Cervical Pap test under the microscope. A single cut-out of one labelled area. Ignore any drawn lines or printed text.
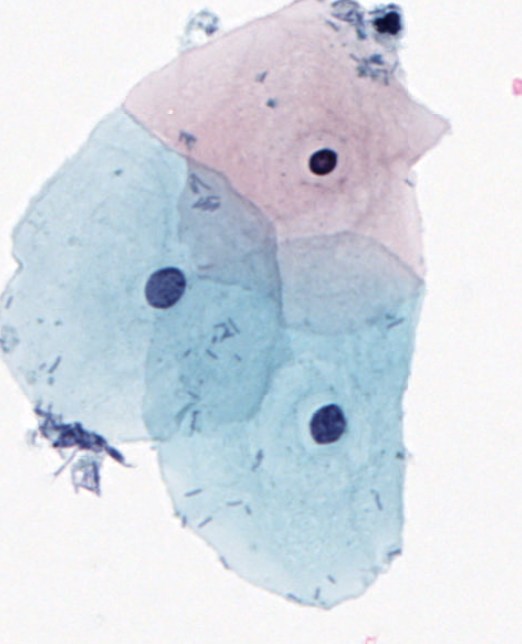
The finding here is intermediate squamous cell(s).